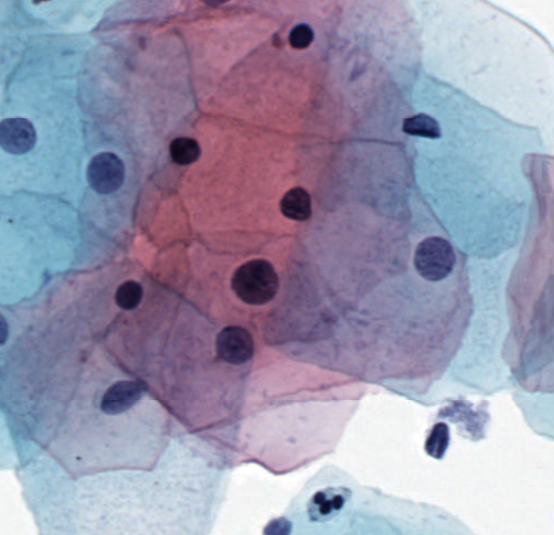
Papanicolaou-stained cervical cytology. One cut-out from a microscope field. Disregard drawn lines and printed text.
Finding: intermediate squamous cell(s)
Category: normal cellular component